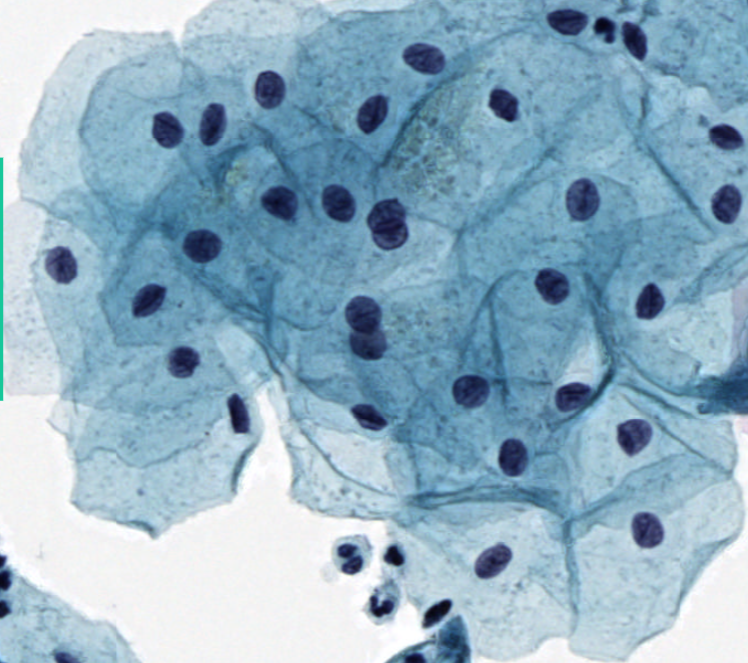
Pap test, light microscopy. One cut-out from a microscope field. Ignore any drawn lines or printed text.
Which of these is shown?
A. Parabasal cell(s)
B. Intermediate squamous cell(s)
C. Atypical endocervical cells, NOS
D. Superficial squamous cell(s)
B. Intermediate squamous cell(s)